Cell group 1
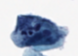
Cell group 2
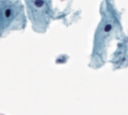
Papanicolaou-stained cervical cytology.
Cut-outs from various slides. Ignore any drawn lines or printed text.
Cell group 1: Gardnerella vaginalis
Cell group 2: Trichomonas vaginalis